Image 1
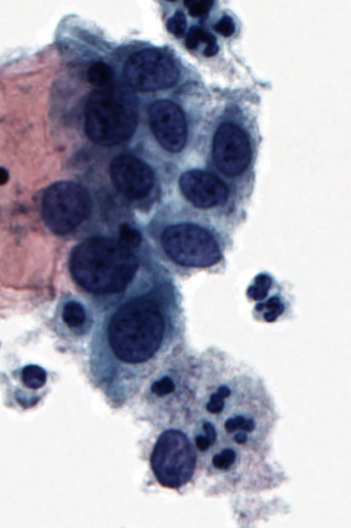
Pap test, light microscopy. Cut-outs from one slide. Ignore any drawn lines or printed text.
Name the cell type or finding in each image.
HSIL. Category: epithelial cell abnormality, squamous.
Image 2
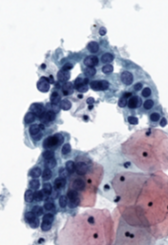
Read as endocervical cell(s).
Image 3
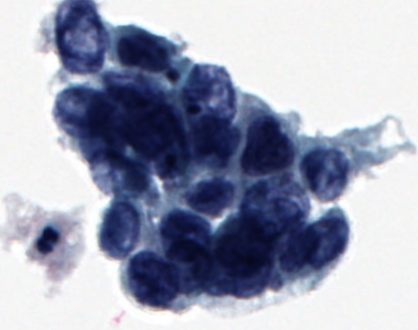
Interpretation: HSIL.
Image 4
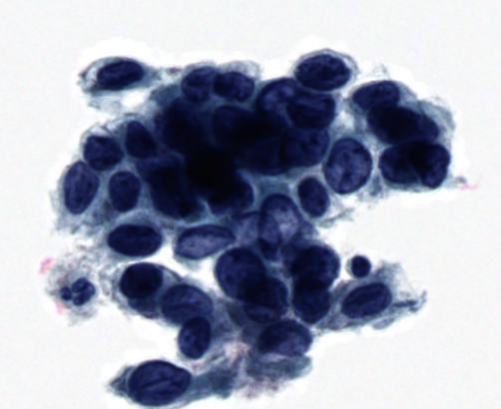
Interpretation: atypical squamous cells, cannot exclude HSIL (ASC-H).
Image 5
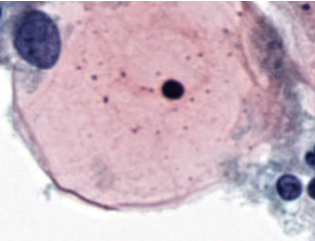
Seen here: superficial squamous cell(s) (category: normal cellular component).
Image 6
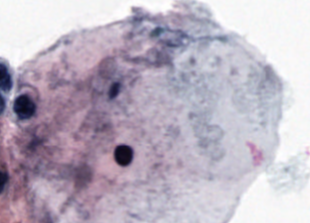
The finding here is superficial squamous cell(s).
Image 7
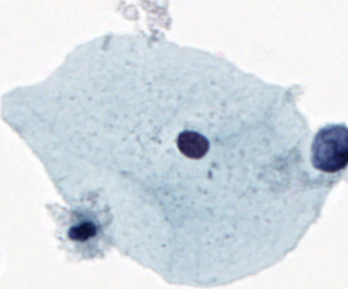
Intermediate squamous cell(s). Category: normal cellular component.
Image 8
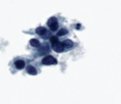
Endometrial cells.